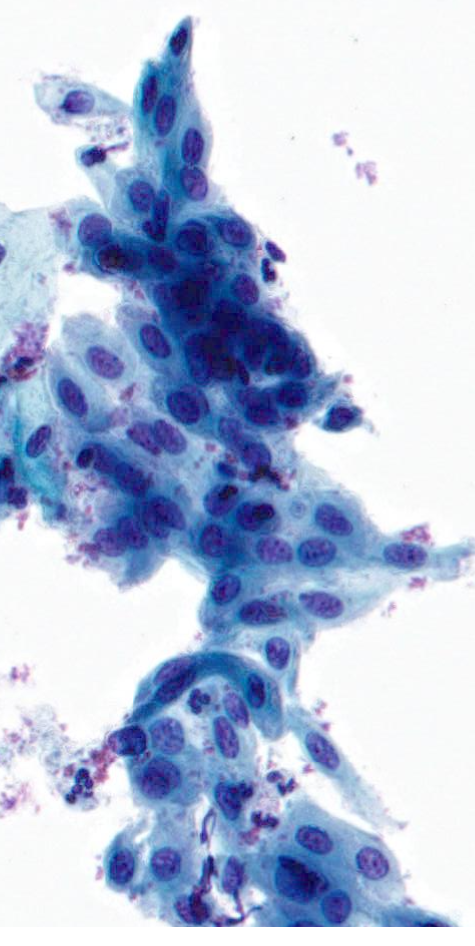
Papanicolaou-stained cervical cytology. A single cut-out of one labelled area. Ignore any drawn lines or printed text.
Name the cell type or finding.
Interpretation: squamous metaplasia.